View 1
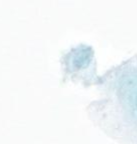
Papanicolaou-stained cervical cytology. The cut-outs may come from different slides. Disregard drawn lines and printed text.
Read as Trichomonas vaginalis.
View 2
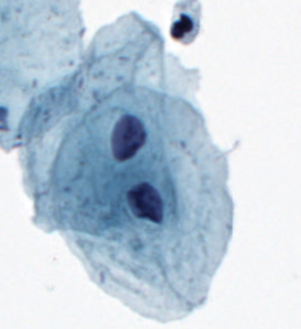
Intermediate squamous cell(s). Category: normal cellular component.